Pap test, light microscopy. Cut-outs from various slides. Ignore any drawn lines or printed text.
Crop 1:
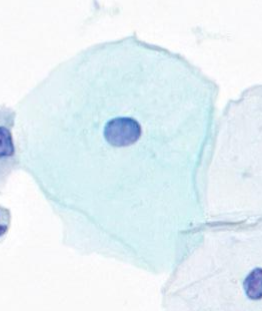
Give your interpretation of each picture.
Read as intermediate squamous cell(s).
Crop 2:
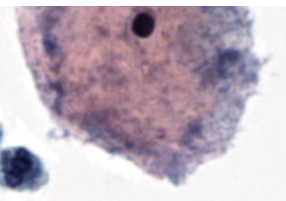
Superficial squamous cell(s).
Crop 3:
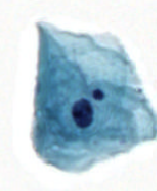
Interpretation: intermediate squamous cell(s).